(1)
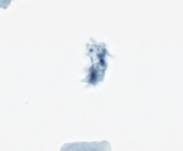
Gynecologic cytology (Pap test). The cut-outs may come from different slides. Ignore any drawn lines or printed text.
Finding: Trichomonas vaginalis
Category: organism
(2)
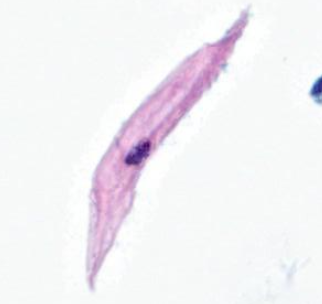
Finding: superficial squamous cell(s)
Category: normal cellular component
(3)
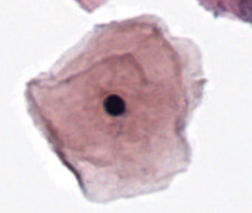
Finding: superficial squamous cell(s)
Category: normal cellular component
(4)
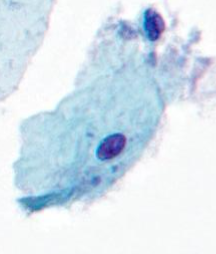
Finding: intermediate squamous cell(s)
Category: normal cellular component
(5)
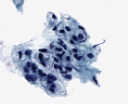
Finding: endocervical cell(s)
Category: normal cellular component